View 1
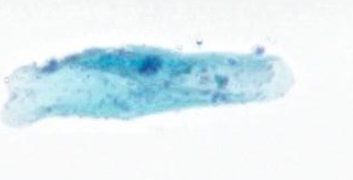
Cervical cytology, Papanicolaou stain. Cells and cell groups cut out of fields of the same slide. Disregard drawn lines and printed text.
Finding: superficial squamous cell(s)
Category: normal cellular component
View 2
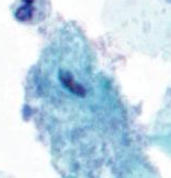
Finding: Gardnerella vaginalis (shift in flora suggestive of bacterial vaginosis)
Category: organism
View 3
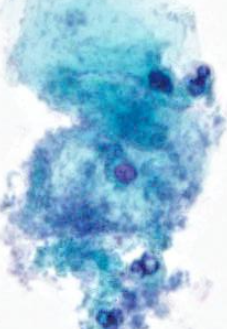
Finding: Gardnerella vaginalis (shift in flora suggestive of bacterial vaginosis)
Category: organism
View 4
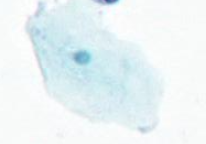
Finding: superficial squamous cell(s)
Category: normal cellular component
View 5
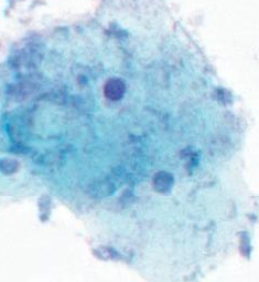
Finding: Gardnerella vaginalis (shift in flora suggestive of bacterial vaginosis)
Category: organism